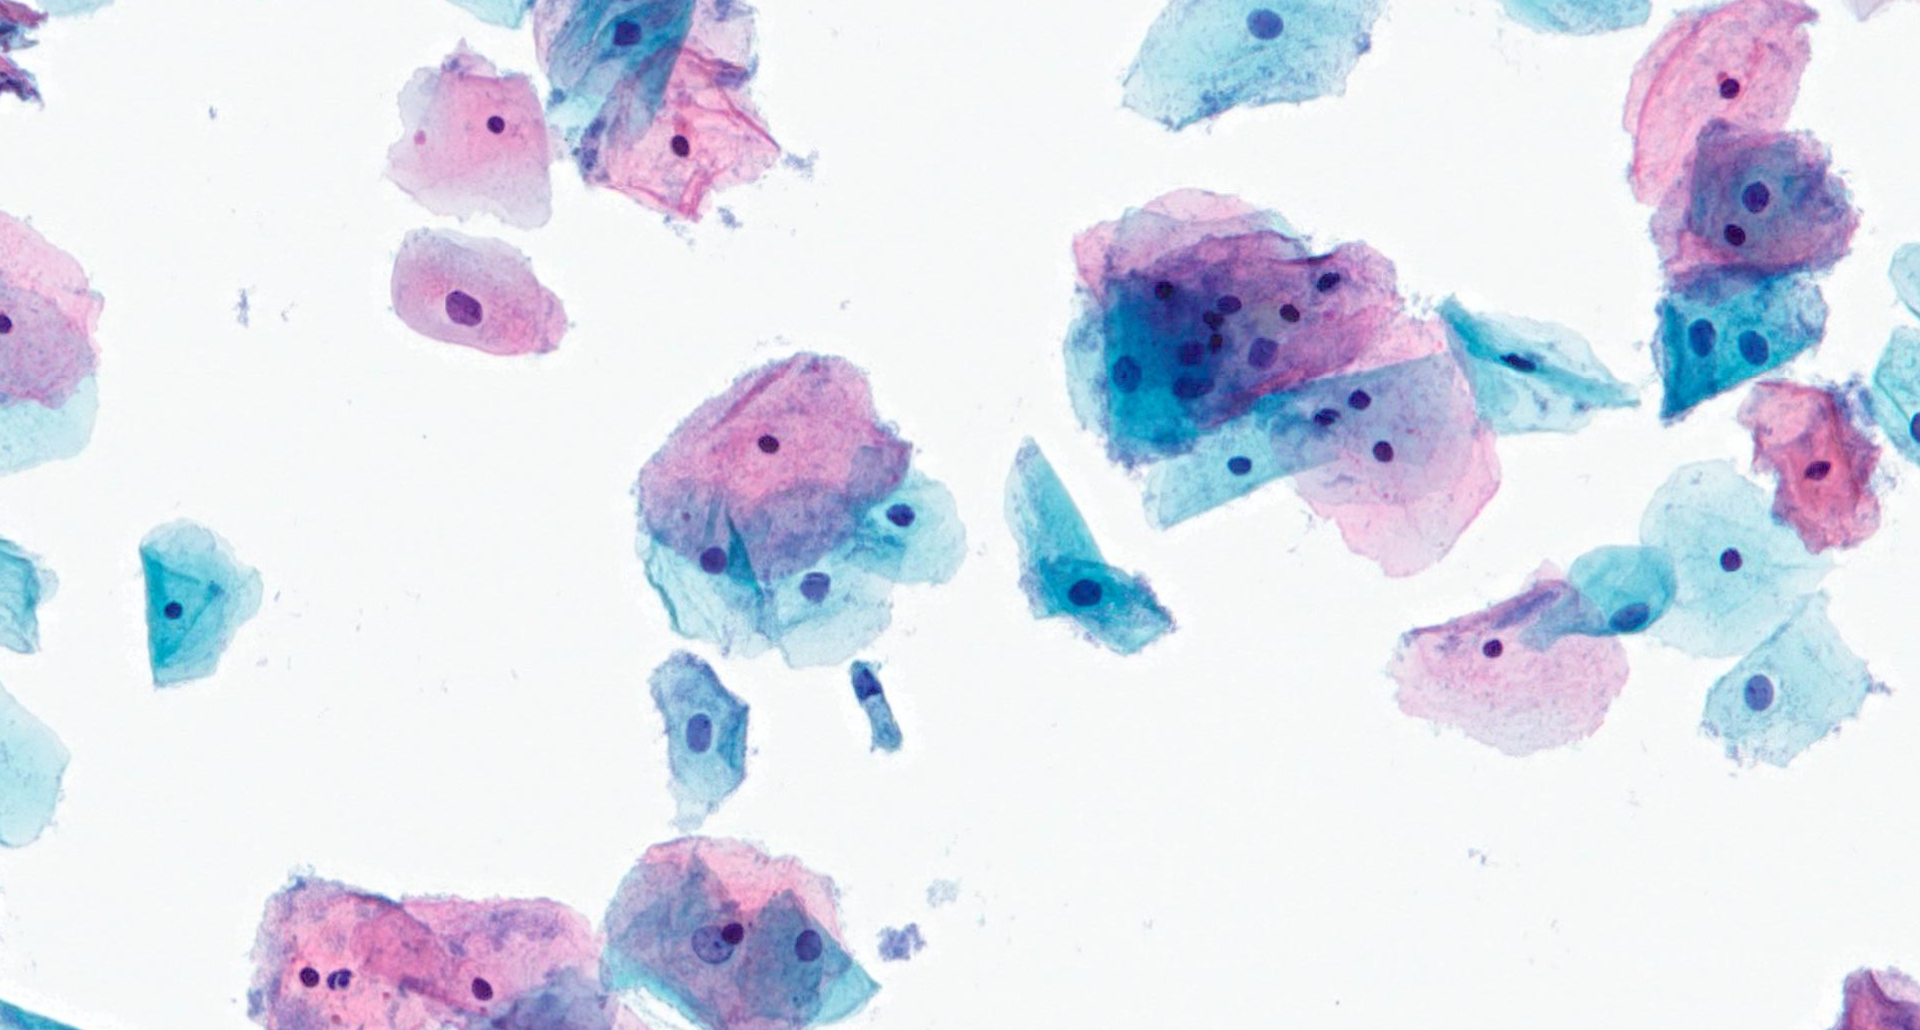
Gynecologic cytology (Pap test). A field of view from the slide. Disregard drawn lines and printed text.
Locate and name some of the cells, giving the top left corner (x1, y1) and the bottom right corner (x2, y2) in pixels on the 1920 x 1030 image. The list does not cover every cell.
1. Superficial squamous cell(s): x1=90, y1=487, x2=295, y2=726
2. Atypical squamous cells of undetermined significance (ASC-US): x1=372, y1=214, x2=586, y2=385
3. Intermediate squamous cell(s): x1=623, y1=437, x2=986, y2=848
4. Atypical squamous cells of undetermined significance (ASC-US): x1=981, y1=266, x2=1290, y2=697
5. Intermediate squamous cell(s): x1=1548, y1=509, x2=1902, y2=771
6. Shift in flora suggestive of bacterial vaginosis: x1=1636, y1=90, x2=1875, y2=435